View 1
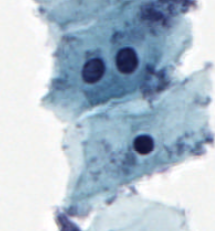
Gynecologic cytology (Pap test).
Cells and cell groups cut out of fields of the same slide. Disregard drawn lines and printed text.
Interpretation: Gardnerella vaginalis (shift in flora suggestive of bacterial vaginosis).
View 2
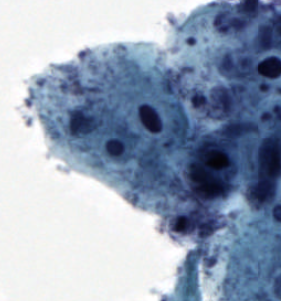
Gardnerella vaginalis (shift in flora suggestive of bacterial vaginosis).
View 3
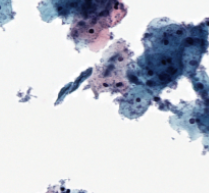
This shows Gardnerella vaginalis (shift in flora suggestive of bacterial vaginosis).
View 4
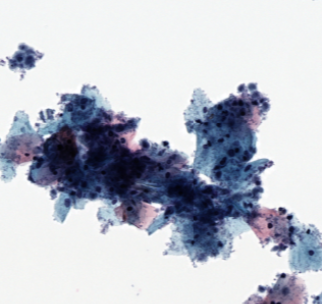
Read as Gardnerella vaginalis (shift in flora suggestive of bacterial vaginosis).
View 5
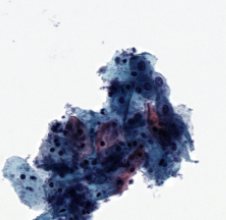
The finding here is Trichomonas vaginalis.
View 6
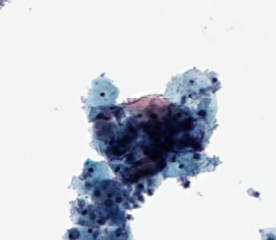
Interpretation: Gardnerella vaginalis (shift in flora suggestive of bacterial vaginosis).